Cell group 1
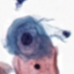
Cervical Pap test under the microscope.
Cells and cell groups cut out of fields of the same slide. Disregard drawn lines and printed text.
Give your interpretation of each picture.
Read as low-grade squamous intraepithelial lesion (LSIL).
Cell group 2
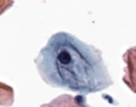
This shows ASC-US.